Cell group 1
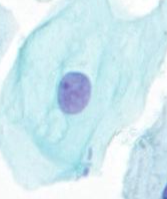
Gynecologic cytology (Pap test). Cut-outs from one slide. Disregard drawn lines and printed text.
Intermediate squamous cell(s). Category: normal cellular component.
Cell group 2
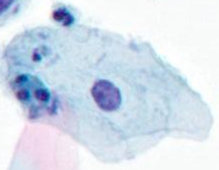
Read as intermediate squamous cell(s).
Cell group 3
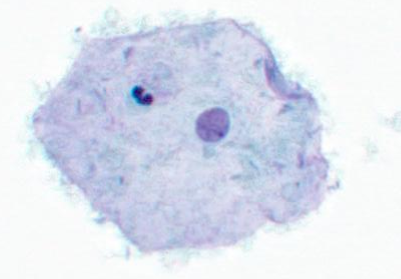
Shift in flora suggestive of bacterial vaginosis.
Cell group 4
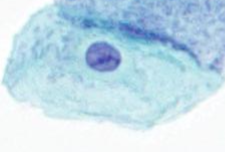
Interpretation: intermediate squamous cell(s).
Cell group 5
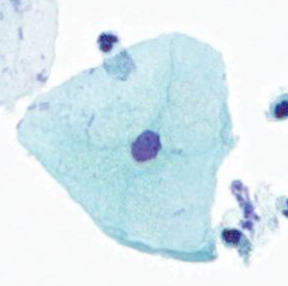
The finding here is intermediate squamous cell(s).
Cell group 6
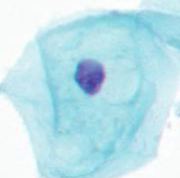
The finding here is intermediate squamous cell(s).
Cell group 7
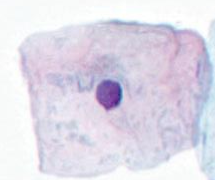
Read as superficial squamous cell(s).
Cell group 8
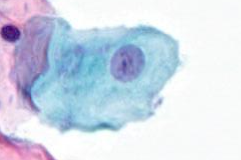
Intermediate squamous cell(s).